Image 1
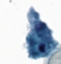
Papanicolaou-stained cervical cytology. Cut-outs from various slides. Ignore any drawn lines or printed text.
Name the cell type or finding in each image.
Shift in flora suggestive of bacterial vaginosis. Category: organism.
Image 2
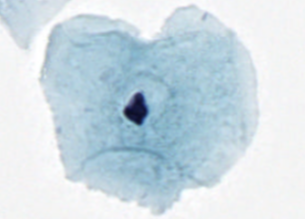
This shows superficial squamous cell(s).
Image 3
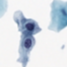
Seen here: ASC-US (category: epithelial cell abnormality, squamous).
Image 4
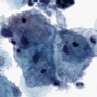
Interpretation: shift in flora suggestive of bacterial vaginosis.
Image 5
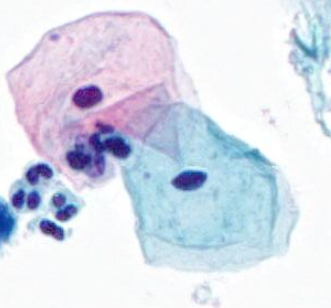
The finding here is superficial squamous cell(s).
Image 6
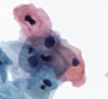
Interpretation: ASC-US.
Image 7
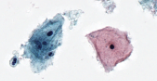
Interpretation: superficial squamous cell(s).
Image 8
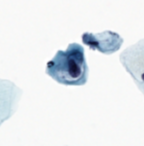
Low-grade squamous intraepithelial lesion (LSIL). Category: epithelial cell abnormality, squamous.